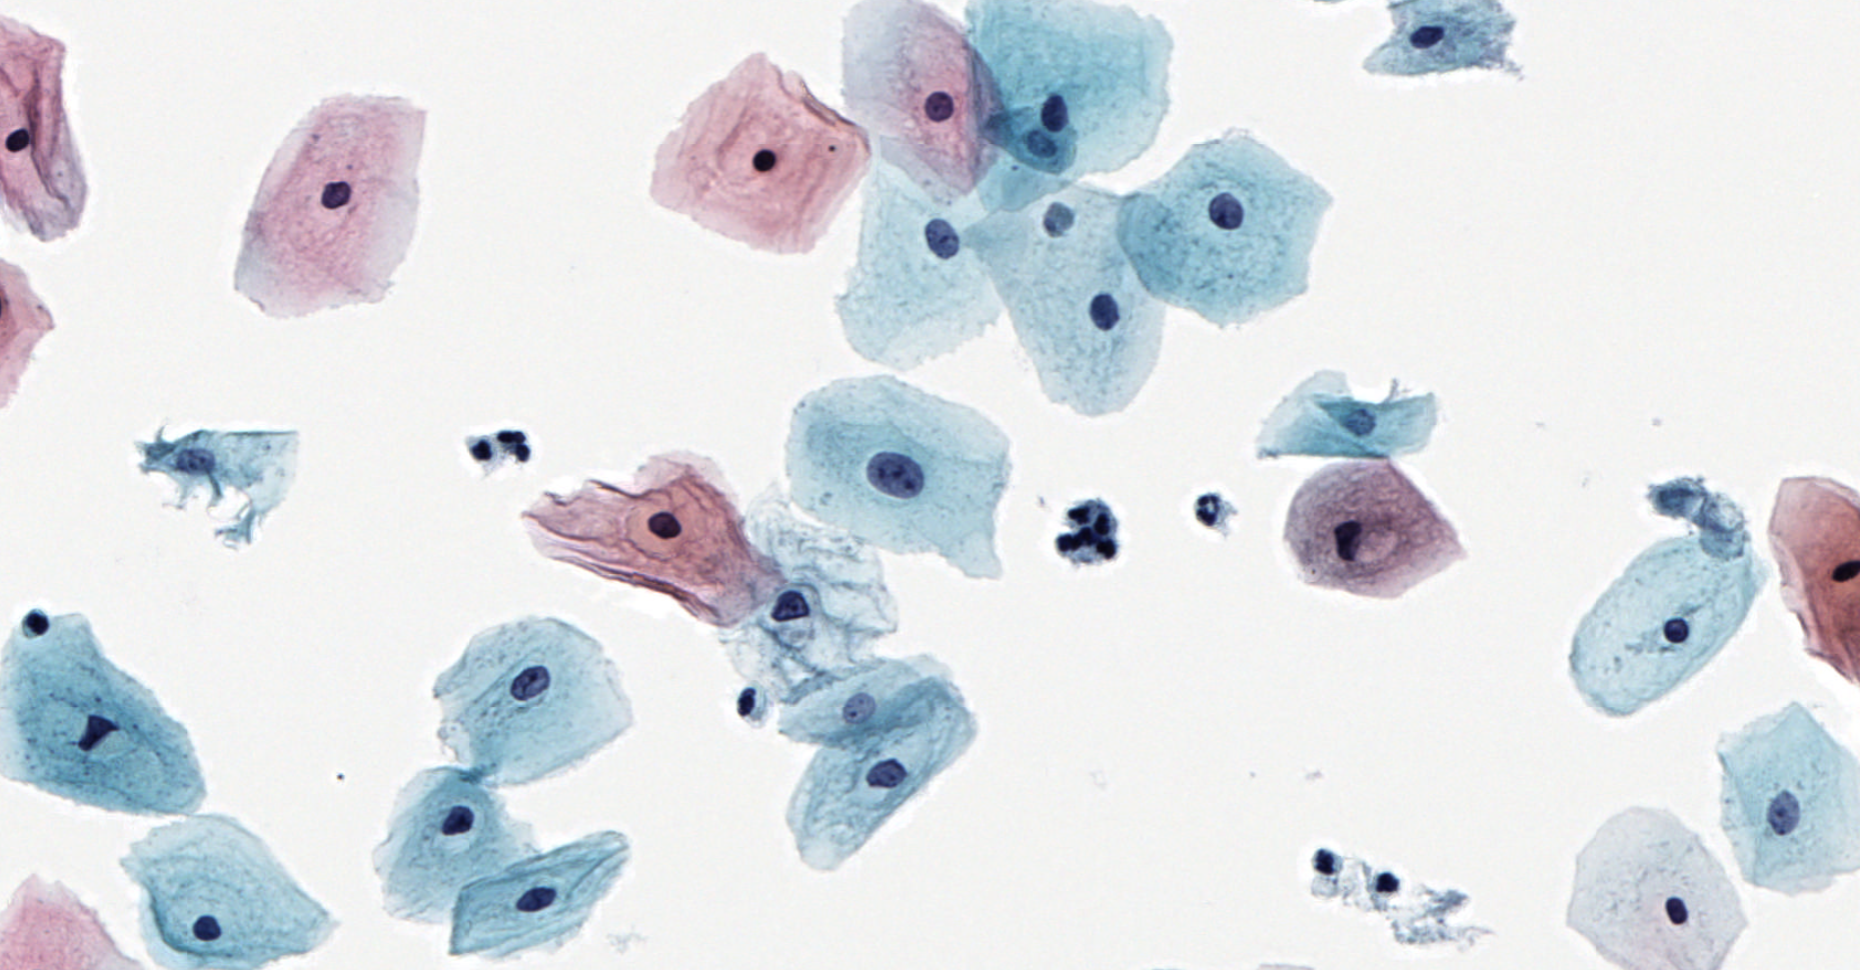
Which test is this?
Papanicolaou-stained cervical cytology.
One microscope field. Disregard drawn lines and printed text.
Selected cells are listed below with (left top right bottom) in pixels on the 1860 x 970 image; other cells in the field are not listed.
Superficial squamous cell(s) at (197 83 532 341)
Intermediate squamous cell(s) at (382 572 670 853)
Intermediate squamous cell(s) at (724 267 1129 672)